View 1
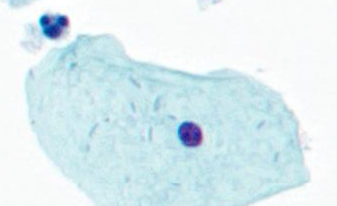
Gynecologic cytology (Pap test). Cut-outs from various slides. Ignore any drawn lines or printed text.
Superficial squamous cell(s). Category: normal cellular component.
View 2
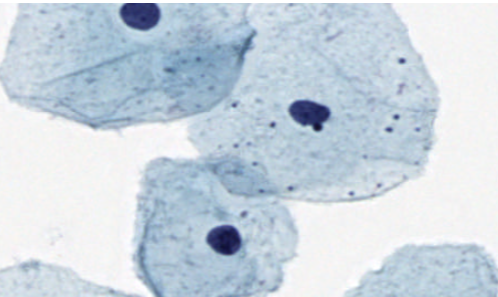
Superficial squamous cell(s). Category: normal cellular component.
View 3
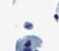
Read as Trichomonas vaginalis.
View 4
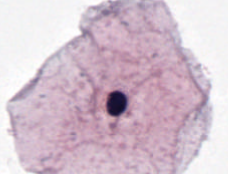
Read as superficial squamous cell(s).
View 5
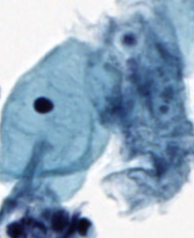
This shows superficial squamous cell(s).